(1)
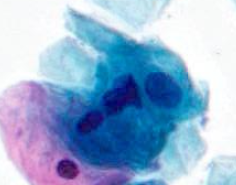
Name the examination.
Cervical cytology, Papanicolaou stain.
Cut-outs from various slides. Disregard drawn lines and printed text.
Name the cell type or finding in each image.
Atypical squamous cells of undetermined significance (ASC-US).
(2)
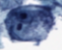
Read as shift in flora suggestive of bacterial vaginosis.
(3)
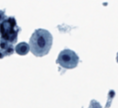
This shows squamous metaplasia.
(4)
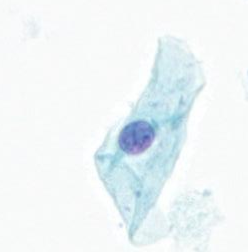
Intermediate squamous cell(s).